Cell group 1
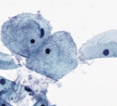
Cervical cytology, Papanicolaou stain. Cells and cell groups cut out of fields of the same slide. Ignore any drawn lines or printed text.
Finding: Gardnerella vaginalis
Category: organism
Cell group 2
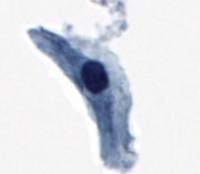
Finding: intermediate squamous cell(s)
Category: normal cellular component
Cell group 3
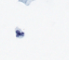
Finding: neutrophil(s)